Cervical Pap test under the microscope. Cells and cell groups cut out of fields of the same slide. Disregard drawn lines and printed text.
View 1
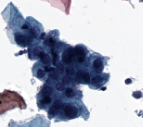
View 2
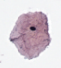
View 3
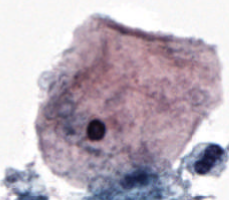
View 1: atypical squamous cells, cannot exclude HSIL (ASC-H)
View 2: superficial squamous cell(s)
View 3: superficial squamous cell(s)